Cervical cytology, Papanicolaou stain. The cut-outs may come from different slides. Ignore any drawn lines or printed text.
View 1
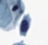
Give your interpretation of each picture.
This shows high-grade squamous intraepithelial lesion (HSIL).
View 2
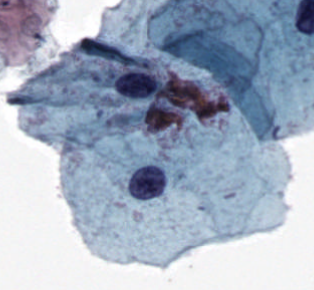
Read as intermediate squamous cell(s).
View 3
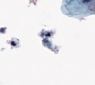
Read as Trichomonas vaginalis.
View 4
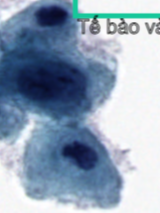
The finding here is parabasal cell(s).
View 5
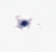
Read as lymphocyte(s).